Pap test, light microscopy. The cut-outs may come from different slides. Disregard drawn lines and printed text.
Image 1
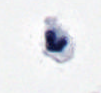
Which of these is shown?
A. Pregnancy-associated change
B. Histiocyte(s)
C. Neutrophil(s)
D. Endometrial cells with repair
C. Neutrophil(s)
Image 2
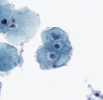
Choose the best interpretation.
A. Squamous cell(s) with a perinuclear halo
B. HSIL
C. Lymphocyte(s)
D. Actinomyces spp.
A. Squamous cell(s) with a perinuclear halo
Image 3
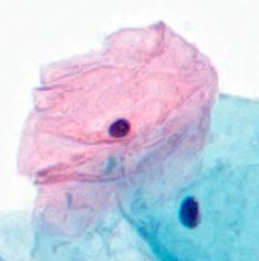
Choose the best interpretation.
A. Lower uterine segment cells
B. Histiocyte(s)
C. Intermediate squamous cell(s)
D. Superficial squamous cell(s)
D. Superficial squamous cell(s)